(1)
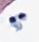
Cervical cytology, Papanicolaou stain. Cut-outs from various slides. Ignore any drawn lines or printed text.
Finding: polymorphonuclear neutrophil(s)
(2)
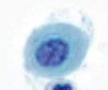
Finding: squamous metaplasia
Category: non-neoplastic finding
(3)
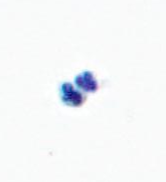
Finding: polymorphonuclear neutrophil(s)
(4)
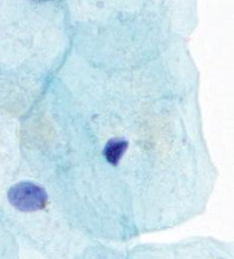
Finding: intermediate squamous cell(s)
Category: normal cellular component
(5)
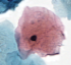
Finding: superficial squamous cell(s)
Category: normal cellular component